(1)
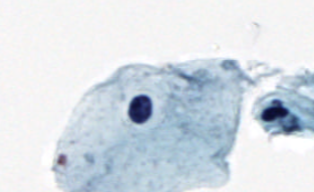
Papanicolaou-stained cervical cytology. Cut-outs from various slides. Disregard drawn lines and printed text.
Seen here: superficial squamous cell(s) (category: normal cellular component).
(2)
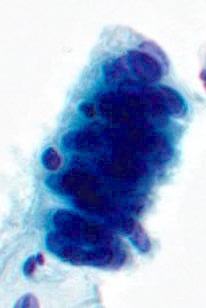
Read as endocervical glandular cell(s).
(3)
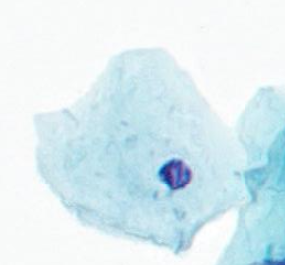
The finding here is superficial squamous cell(s).
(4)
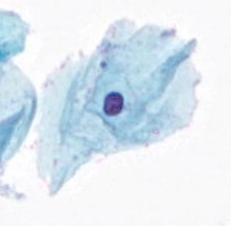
Seen here: superficial squamous cell(s) (category: normal cellular component).
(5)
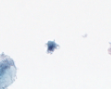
The finding here is Trichomonas vaginalis.